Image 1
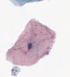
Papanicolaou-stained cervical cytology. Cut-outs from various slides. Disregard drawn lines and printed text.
The finding here is superficial squamous cell(s).
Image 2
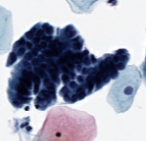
Endocervical glandular cell(s). Category: normal cellular component.
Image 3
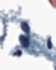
Read as endocervical glandular cell(s).
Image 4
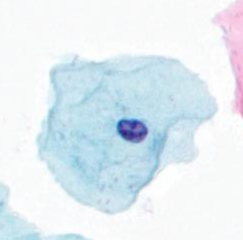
Read as intermediate squamous cell(s).